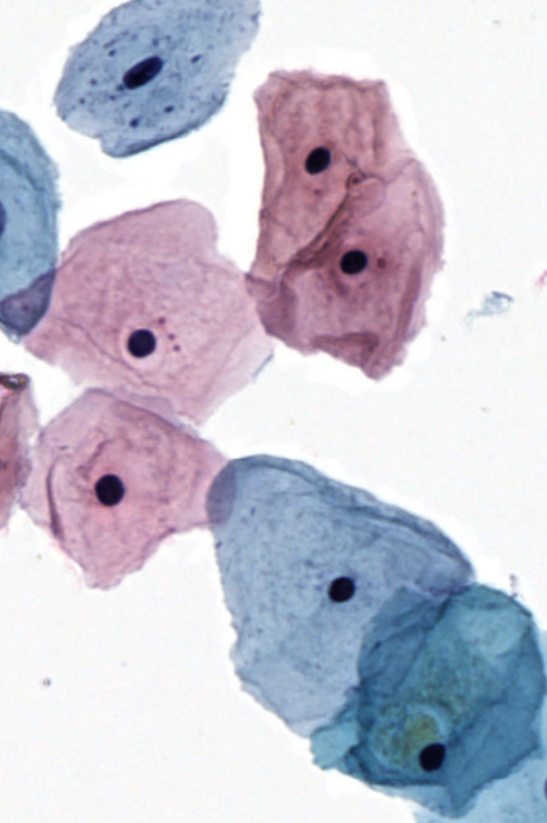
Cervical Pap test under the microscope.
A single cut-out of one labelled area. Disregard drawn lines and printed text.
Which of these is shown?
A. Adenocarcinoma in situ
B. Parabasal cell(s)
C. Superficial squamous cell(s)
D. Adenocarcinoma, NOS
C. Superficial squamous cell(s)